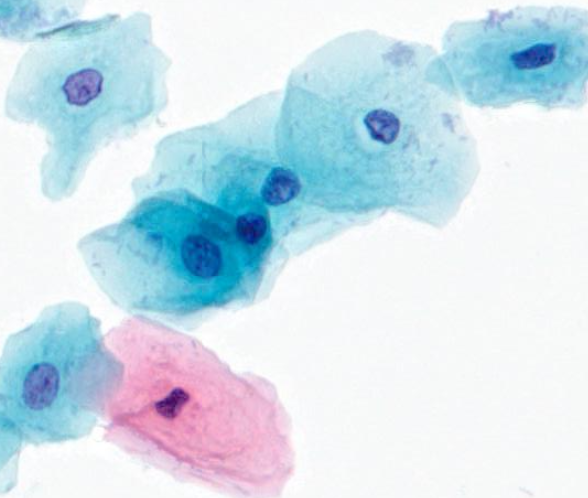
Pap test, light microscopy.
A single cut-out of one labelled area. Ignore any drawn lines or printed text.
Interpretation: intermediate squamous cell(s).